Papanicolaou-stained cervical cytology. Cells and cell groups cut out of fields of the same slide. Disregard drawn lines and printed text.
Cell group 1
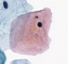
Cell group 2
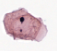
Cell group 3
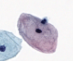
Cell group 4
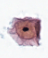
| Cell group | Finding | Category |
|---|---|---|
| 1 | superficial squamous cell(s) | normal cellular component |
| 2 | superficial squamous cell(s) | normal cellular component |
| 3 | superficial squamous cell(s) | normal cellular component |
| 4 | superficial squamous cell(s) | normal cellular component |